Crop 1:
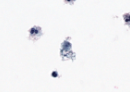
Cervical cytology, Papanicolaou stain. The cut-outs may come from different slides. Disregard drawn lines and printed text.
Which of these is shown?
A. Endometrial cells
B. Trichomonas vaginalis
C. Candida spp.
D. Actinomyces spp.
B. Trichomonas vaginalis
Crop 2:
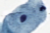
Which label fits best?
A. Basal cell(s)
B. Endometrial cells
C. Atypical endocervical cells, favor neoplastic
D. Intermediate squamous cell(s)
D. Intermediate squamous cell(s)
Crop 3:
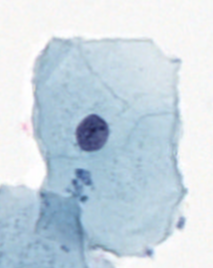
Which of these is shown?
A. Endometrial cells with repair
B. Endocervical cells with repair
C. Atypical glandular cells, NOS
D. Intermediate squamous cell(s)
D. Intermediate squamous cell(s)